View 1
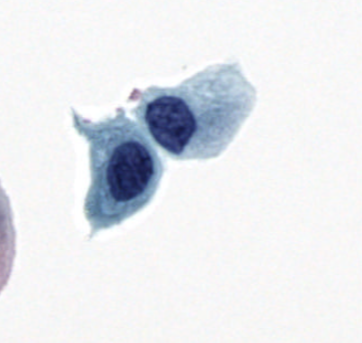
Papanicolaou-stained cervical cytology.
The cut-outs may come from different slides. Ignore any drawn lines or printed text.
Seen here: ASC-H (category: epithelial cell abnormality, squamous).
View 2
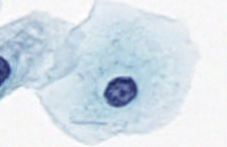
This shows intermediate squamous cell(s).
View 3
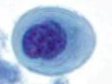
Interpretation: ASC-H.
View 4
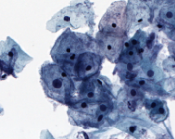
Read as Gardnerella vaginalis.
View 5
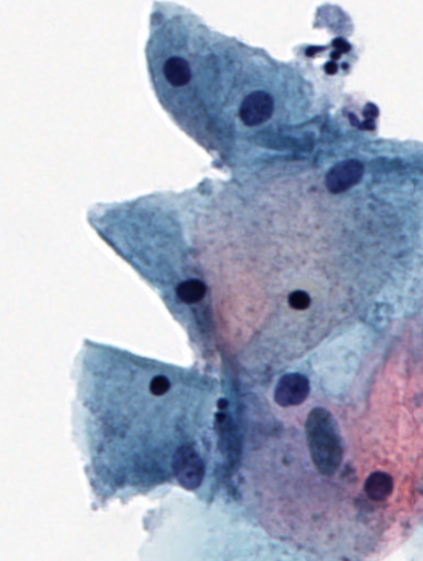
Gardnerella vaginalis. Category: organism.